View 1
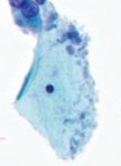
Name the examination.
Papanicolaou-stained cervical cytology.
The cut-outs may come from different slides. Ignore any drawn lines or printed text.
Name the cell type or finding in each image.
Seen here: superficial squamous cell(s) (category: normal cellular component).
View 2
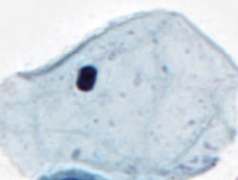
Interpretation: superficial squamous cell(s).
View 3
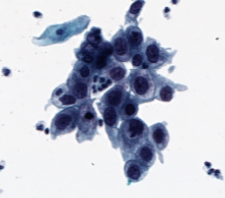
Read as HSIL.
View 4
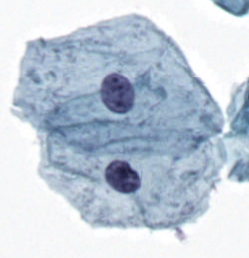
Intermediate squamous cell(s).
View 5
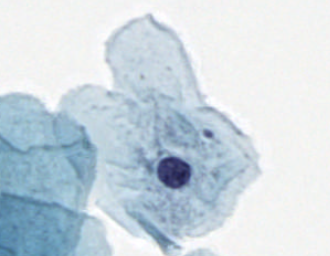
This shows intermediate squamous cell(s).
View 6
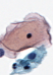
Read as superficial squamous cell(s).
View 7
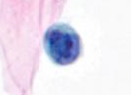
Histiocyte(s).
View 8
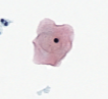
Superficial squamous cell(s). Category: normal cellular component.